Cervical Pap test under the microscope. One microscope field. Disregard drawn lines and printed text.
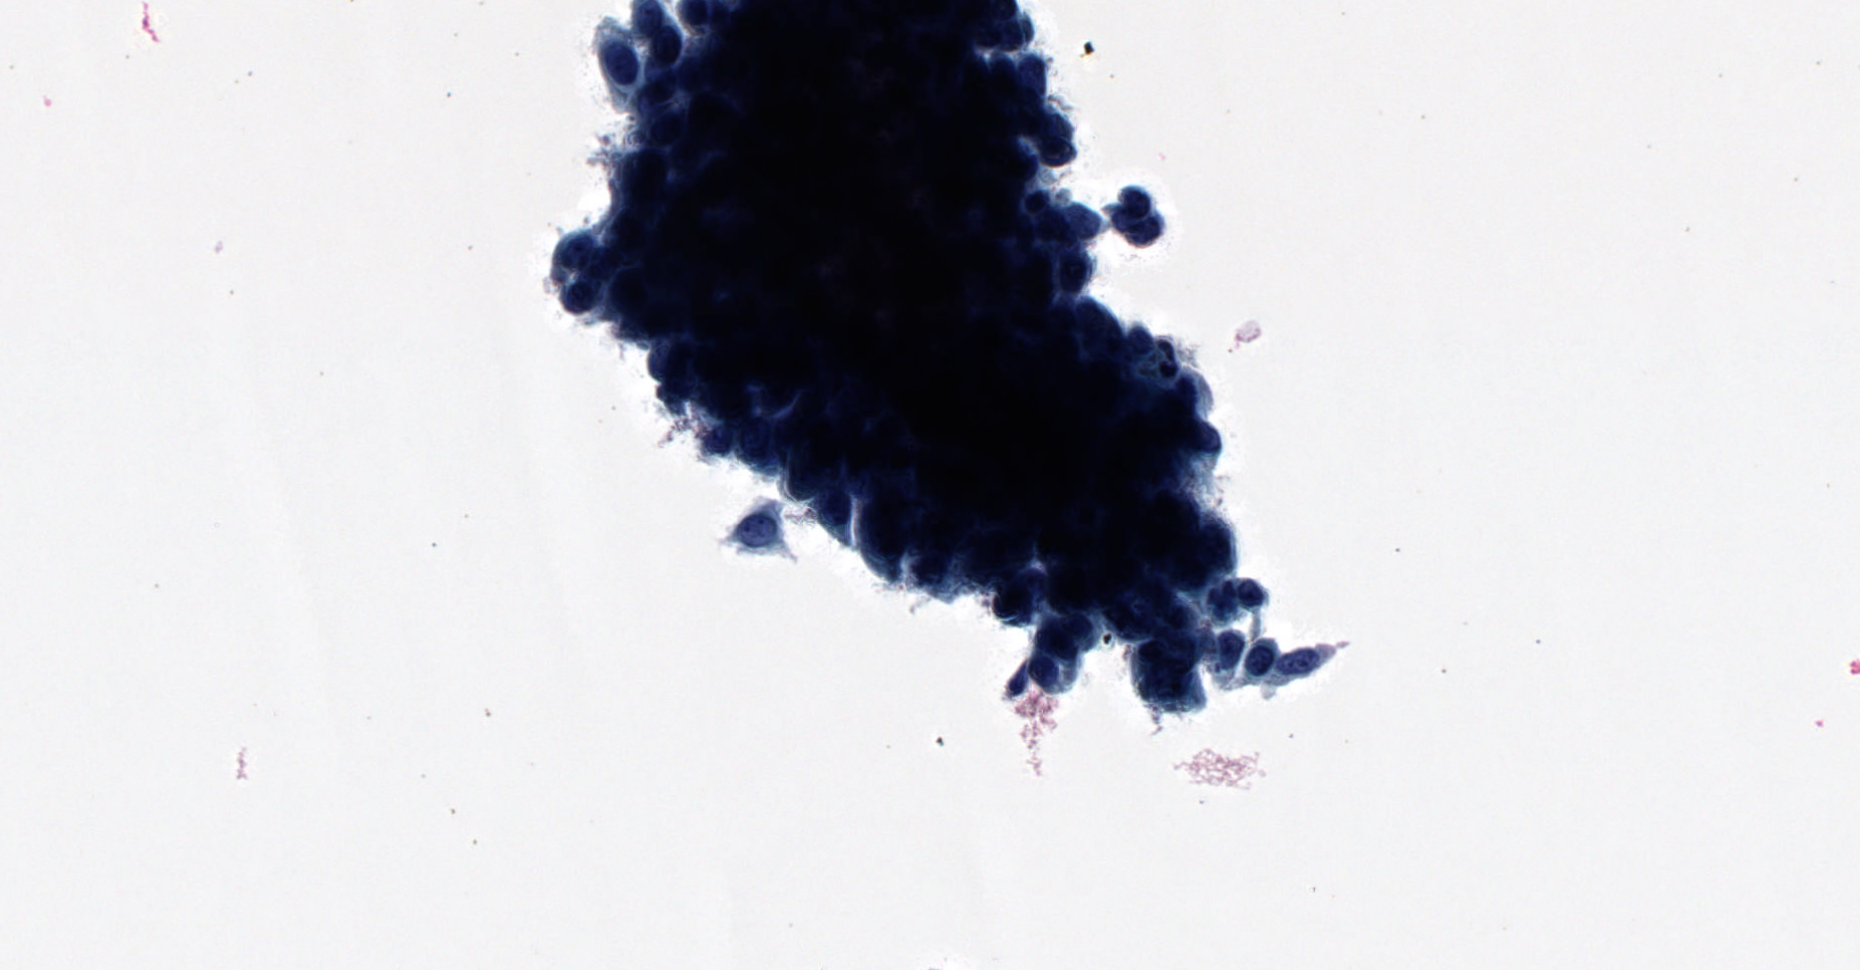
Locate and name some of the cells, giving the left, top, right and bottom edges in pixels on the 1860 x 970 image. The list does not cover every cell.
1. Atypical squamous cells, cannot exclude HSIL (ASC-H): left=420, top=19, right=1478, bottom=735